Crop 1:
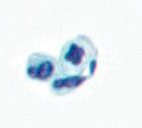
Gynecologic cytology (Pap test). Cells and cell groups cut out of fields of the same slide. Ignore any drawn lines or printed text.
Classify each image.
Read as neutrophil(s).
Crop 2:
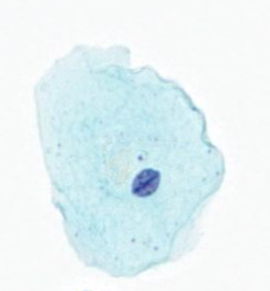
The finding here is intermediate squamous cell(s).
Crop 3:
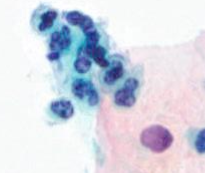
Read as neutrophil(s).